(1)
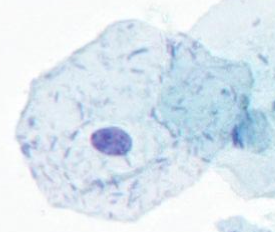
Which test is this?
Cervical Pap test under the microscope.
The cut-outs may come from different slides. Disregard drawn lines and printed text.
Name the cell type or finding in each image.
Seen here: intermediate squamous cell(s) (category: normal cellular component).
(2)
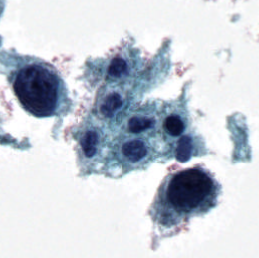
High-grade squamous intraepithelial lesion (HSIL).
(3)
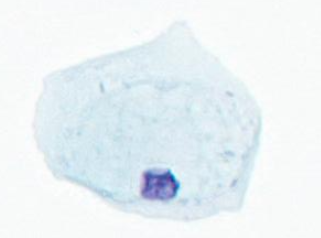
Read as superficial squamous cell(s).
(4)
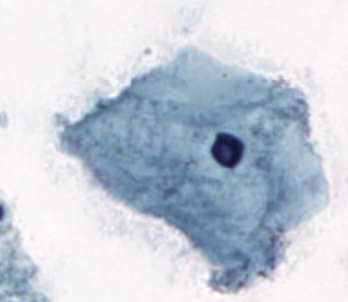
Superficial squamous cell(s).
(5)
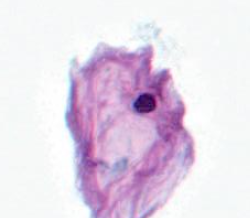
The finding here is superficial squamous cell(s).
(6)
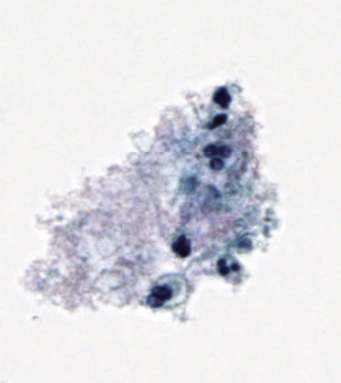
This shows neutrophil(s).